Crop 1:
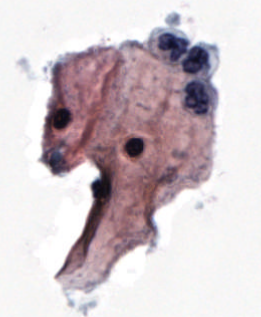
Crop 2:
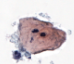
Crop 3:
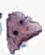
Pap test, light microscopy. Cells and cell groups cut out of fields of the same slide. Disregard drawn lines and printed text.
Crop 1: superficial squamous cell(s)
Crop 2: superficial squamous cell(s)
Crop 3: superficial squamous cell(s)